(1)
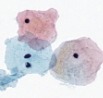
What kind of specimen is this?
Cervical Pap test under the microscope.
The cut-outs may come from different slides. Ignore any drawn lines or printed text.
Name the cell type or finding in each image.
Superficial squamous cell(s).
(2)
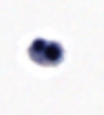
This shows polymorphonuclear neutrophil(s).
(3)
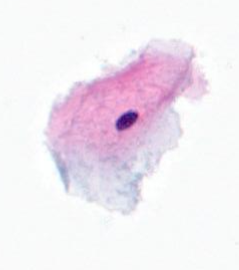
Interpretation: superficial squamous cell(s).
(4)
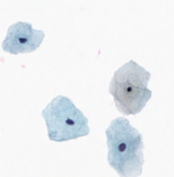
Seen here: intermediate squamous cell(s) (category: normal cellular component).
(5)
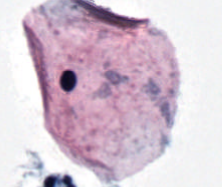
Superficial squamous cell(s). Category: normal cellular component.
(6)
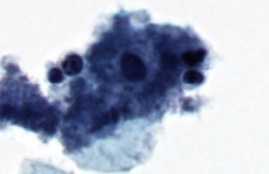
Seen here: shift in flora suggestive of bacterial vaginosis (category: organism).
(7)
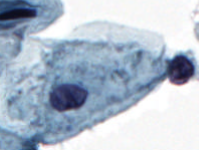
Intermediate squamous cell(s). Category: normal cellular component.
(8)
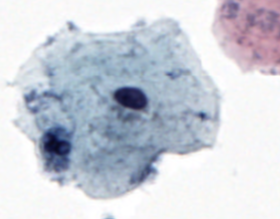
Shift in flora suggestive of bacterial vaginosis.